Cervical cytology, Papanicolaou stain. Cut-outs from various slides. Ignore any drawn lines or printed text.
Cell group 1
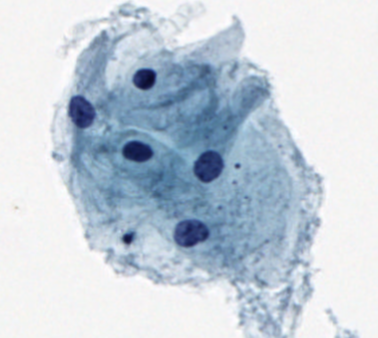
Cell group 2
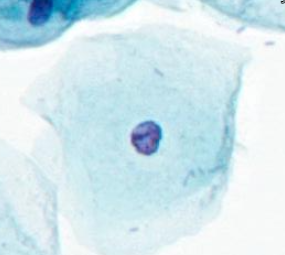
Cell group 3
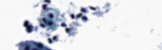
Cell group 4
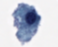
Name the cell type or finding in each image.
Cell group 1: superficial squamous cell(s)
Cell group 2: superficial squamous cell(s)
Cell group 3: neutrophil(s)
Cell group 4: LSIL